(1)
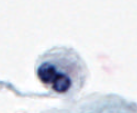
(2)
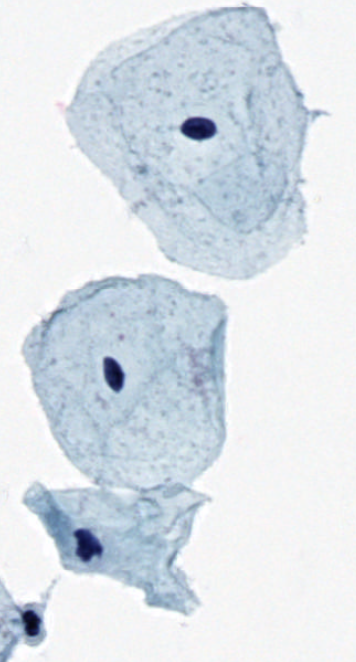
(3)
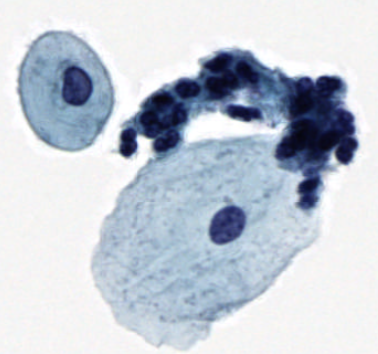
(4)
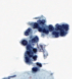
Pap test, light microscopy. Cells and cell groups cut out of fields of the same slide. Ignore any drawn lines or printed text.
{"image_1": "neutrophil(s)", "image_2": "superficial squamous cell(s)", "image_3": "intermediate squamous cell(s)", "image_4": "neutrophil(s)"}